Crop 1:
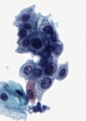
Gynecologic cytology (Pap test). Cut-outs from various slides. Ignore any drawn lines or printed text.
{"finding": "HSIL", "category": "epithelial cell abnormality, squamous"}
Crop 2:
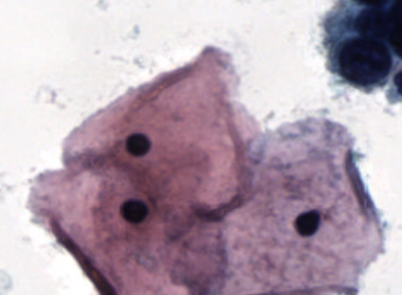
{"finding": "superficial squamous cell(s)", "category": "normal cellular component"}
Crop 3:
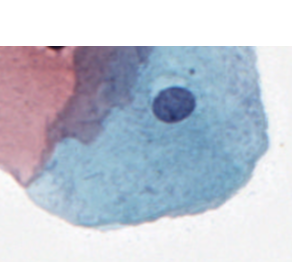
{"finding": "intermediate squamous cell(s)", "category": "normal cellular component"}